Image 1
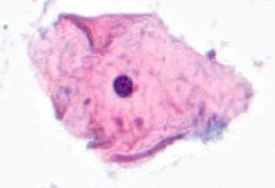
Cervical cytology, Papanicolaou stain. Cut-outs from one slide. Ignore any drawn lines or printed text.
Finding: superficial squamous cell(s)
Category: normal cellular component
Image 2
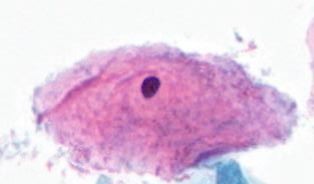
Finding: superficial squamous cell(s)
Category: normal cellular component
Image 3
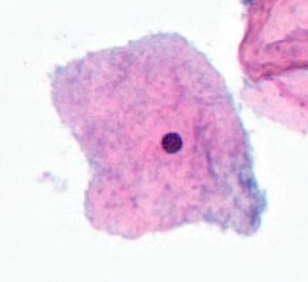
Finding: shift in flora suggestive of bacterial vaginosis
Category: organism
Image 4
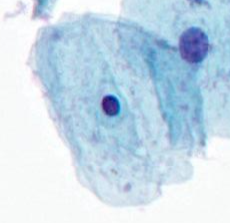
Finding: superficial squamous cell(s)
Category: normal cellular component